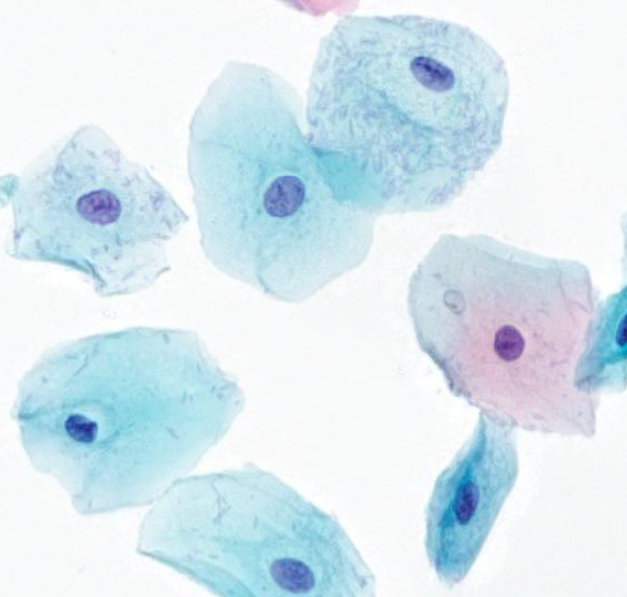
Pap test, light microscopy.
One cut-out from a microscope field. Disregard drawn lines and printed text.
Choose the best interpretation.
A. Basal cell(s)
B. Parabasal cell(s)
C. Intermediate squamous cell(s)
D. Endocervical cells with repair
C. Intermediate squamous cell(s)